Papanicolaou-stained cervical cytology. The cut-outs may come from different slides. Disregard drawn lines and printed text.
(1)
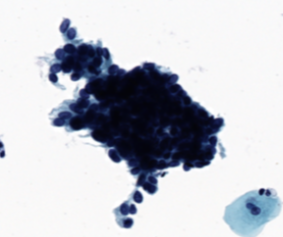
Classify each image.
Read as atypical endocervical cells, NOS.
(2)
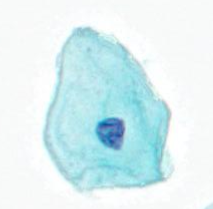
Interpretation: intermediate squamous cell(s).
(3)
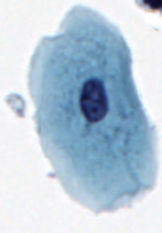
Interpretation: intermediate squamous cell(s).
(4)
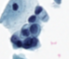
Endocervical cell(s). Category: normal cellular component.
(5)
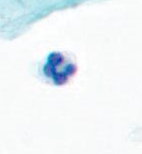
Neutrophil(s).